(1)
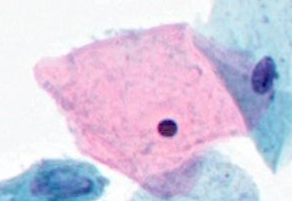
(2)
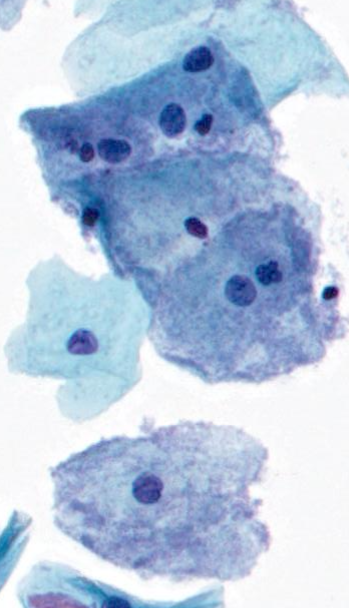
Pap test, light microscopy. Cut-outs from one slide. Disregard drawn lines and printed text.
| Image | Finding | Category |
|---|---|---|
| 1 | superficial squamous cell(s) | normal cellular component |
| 2 | Gardnerella vaginalis (shift in flora suggestive of bacterial vaginosis) | organism |